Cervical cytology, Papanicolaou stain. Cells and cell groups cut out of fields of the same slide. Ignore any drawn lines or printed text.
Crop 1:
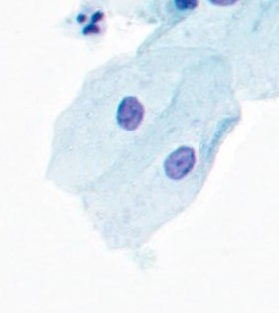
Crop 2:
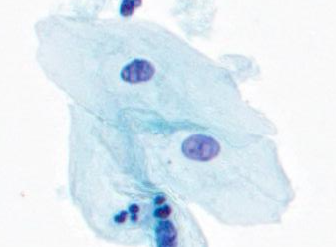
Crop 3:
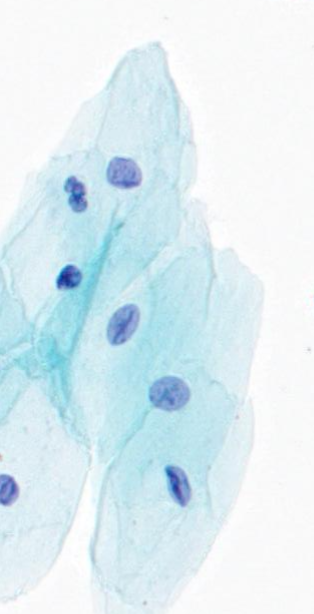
Crop 1: intermediate squamous cell(s)
Crop 2: intermediate squamous cell(s)
Crop 3: intermediate squamous cell(s)